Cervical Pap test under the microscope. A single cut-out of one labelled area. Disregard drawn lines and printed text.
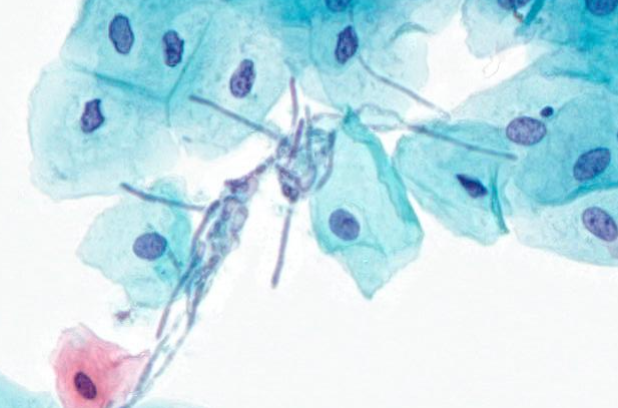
Finding: fungal organisms morphologically consistent with Candida spp.
Category: organism